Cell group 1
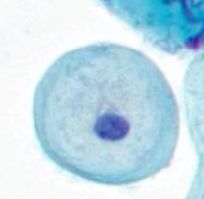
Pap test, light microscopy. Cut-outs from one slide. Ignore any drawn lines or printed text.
{"finding": "intermediate squamous cell(s)", "category": "normal cellular component"}
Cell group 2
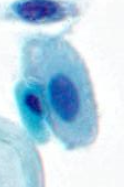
{"finding": "squamous metaplasia", "category": "non-neoplastic finding"}
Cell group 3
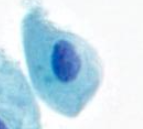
{"finding": "squamous metaplasia", "category": "non-neoplastic finding"}
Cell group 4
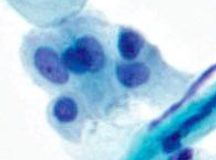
{"finding": "squamous metaplasia", "category": "non-neoplastic finding"}